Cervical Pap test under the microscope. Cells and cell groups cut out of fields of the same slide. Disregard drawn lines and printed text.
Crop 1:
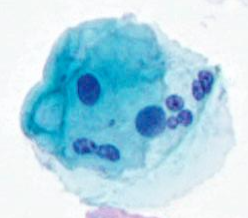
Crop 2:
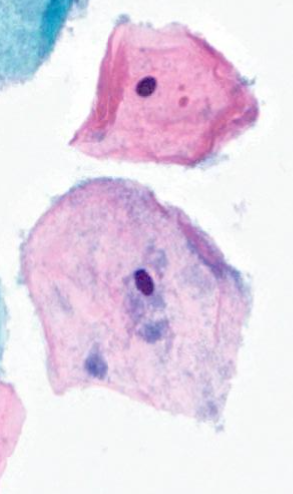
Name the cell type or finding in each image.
Crop 1: intermediate squamous cell(s)
Crop 2: superficial squamous cell(s)